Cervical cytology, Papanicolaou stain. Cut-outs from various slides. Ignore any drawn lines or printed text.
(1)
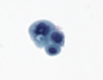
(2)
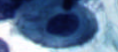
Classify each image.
Image 1: atypical squamous cells, cannot exclude HSIL (ASC-H)
Image 2: squamous metaplasia